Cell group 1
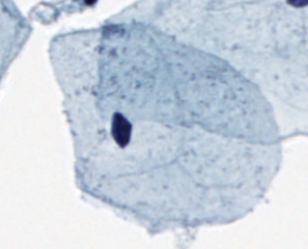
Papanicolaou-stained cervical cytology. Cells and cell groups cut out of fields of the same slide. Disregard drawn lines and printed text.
{"finding": "superficial squamous cell(s)", "category": "normal cellular component"}
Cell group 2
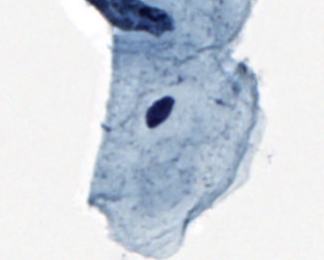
{"finding": "superficial squamous cell(s)", "category": "normal cellular component"}
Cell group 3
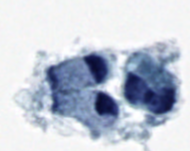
{"finding": "endocervical cell(s)", "category": "normal cellular component"}
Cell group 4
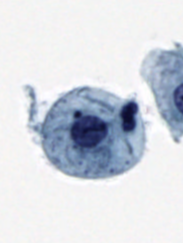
{"finding": "parabasal cell(s)", "category": "normal cellular component"}
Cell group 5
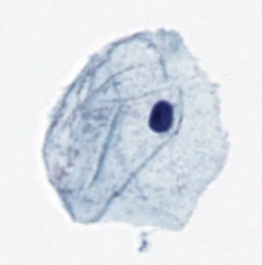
{"finding": "superficial squamous cell(s)", "category": "normal cellular component"}
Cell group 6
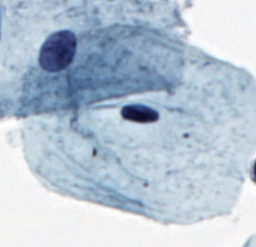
{"finding": "superficial squamous cell(s)", "category": "normal cellular component"}